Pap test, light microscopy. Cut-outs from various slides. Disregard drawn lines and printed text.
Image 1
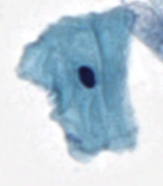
Finding: superficial squamous cell(s)
Category: normal cellular component
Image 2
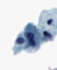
Finding: ASC-H
Category: epithelial cell abnormality, squamous
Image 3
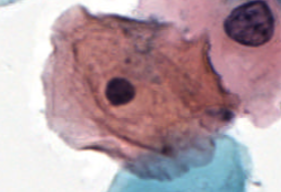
Finding: low-grade squamous intraepithelial lesion (LSIL)
Category: epithelial cell abnormality, squamous
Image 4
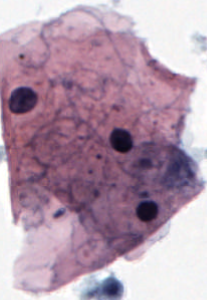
Finding: superficial squamous cell(s)
Category: normal cellular component